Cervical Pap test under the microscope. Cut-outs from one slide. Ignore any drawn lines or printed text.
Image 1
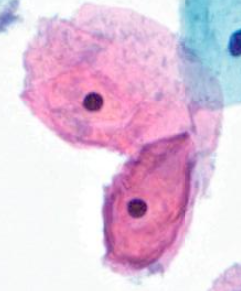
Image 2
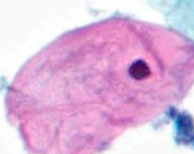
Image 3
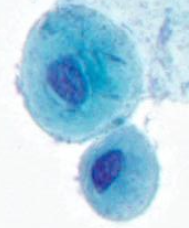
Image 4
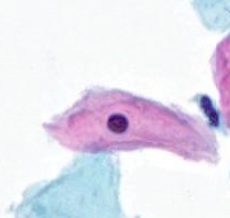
Image 1: superficial squamous cell(s)
Image 2: superficial squamous cell(s)
Image 3: squamous metaplasia
Image 4: superficial squamous cell(s)